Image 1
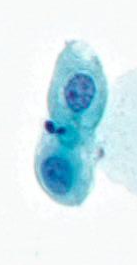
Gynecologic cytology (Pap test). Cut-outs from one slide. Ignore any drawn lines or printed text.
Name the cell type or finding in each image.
Squamous metaplasia.
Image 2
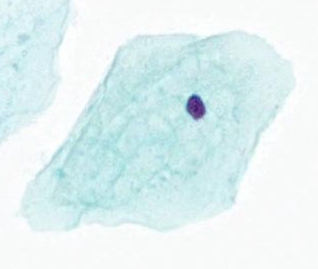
This shows superficial squamous cell(s).
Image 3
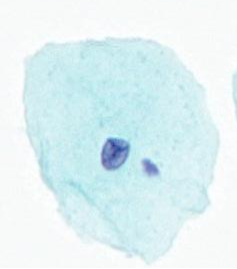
Read as intermediate squamous cell(s).
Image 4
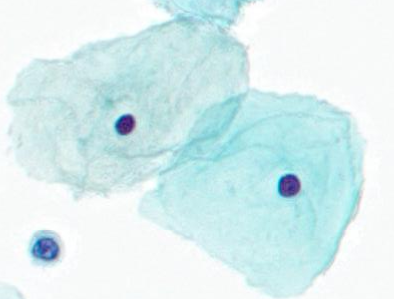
Seen here: superficial squamous cell(s) (category: normal cellular component).
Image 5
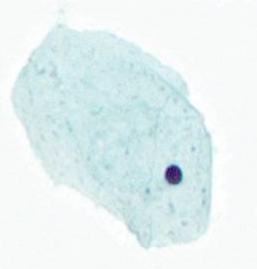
The finding here is superficial squamous cell(s).
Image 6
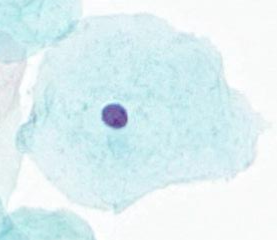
Interpretation: superficial squamous cell(s).
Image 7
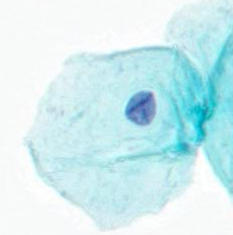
Intermediate squamous cell(s).
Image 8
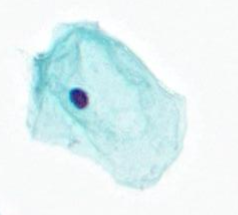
Superficial squamous cell(s).